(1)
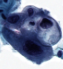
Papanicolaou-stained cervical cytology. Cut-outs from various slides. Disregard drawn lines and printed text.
Seen here: high-grade squamous intraepithelial lesion (HSIL) (category: epithelial cell abnormality, squamous).
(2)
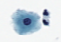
Seen here: squamous metaplasia (category: non-neoplastic finding).
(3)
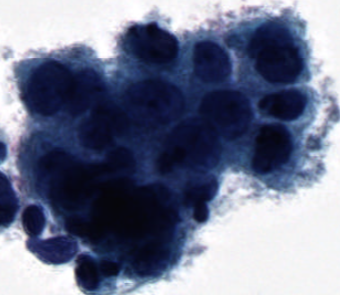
Interpretation: atypical squamous cells, cannot exclude HSIL (ASC-H).
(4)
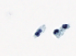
Interpretation: neutrophil(s).
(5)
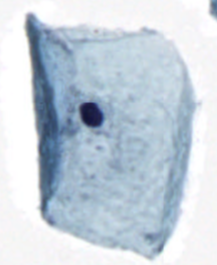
Superficial squamous cell(s).
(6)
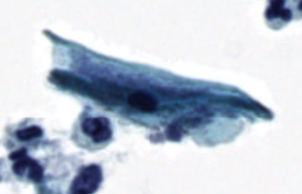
Seen here: superficial squamous cell(s) (category: normal cellular component).